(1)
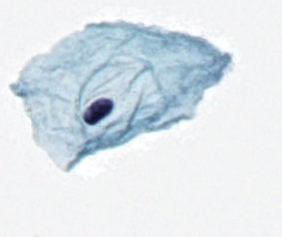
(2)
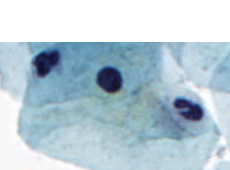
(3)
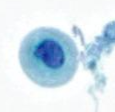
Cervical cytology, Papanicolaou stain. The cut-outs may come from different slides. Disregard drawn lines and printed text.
Image 1: superficial squamous cell(s)
Image 2: intermediate squamous cell(s)
Image 3: parabasal cell(s)